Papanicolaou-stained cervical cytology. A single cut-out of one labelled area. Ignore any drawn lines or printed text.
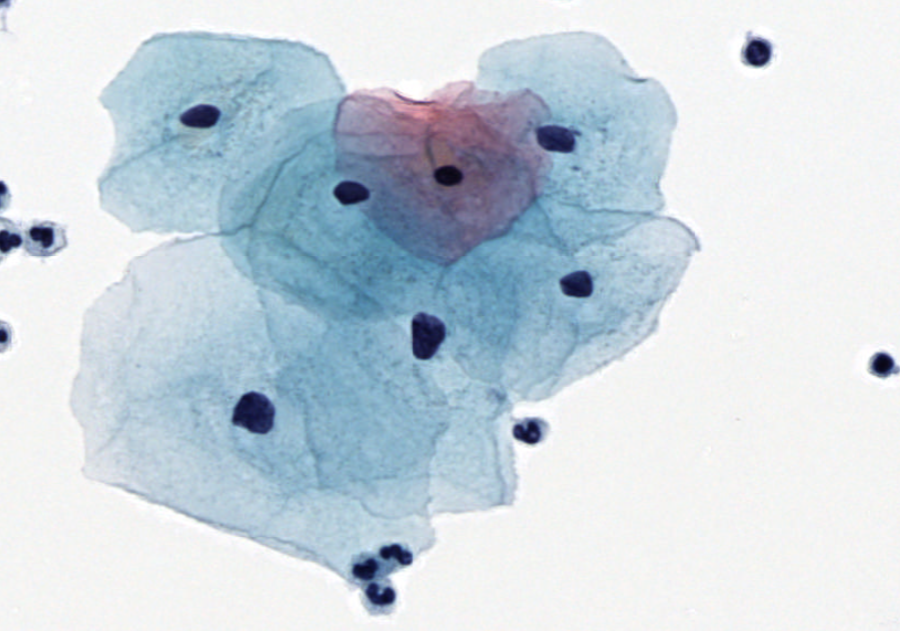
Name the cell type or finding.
Read as intermediate squamous cell(s).